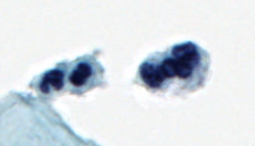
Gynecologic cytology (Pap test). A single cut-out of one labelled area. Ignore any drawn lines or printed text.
Neutrophil(s).